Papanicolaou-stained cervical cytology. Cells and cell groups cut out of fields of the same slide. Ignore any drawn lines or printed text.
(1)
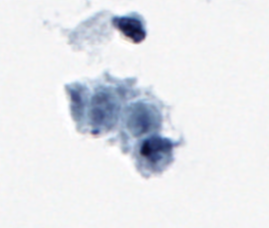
Finding: Trichomonas vaginalis
Category: organism
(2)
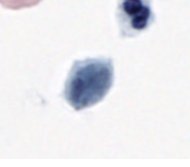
Finding: Trichomonas vaginalis
Category: organism
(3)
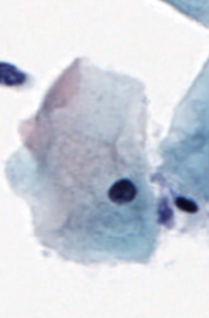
Finding: superficial squamous cell(s)
Category: normal cellular component
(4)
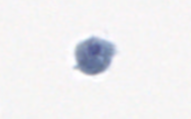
Finding: Trichomonas vaginalis
Category: organism